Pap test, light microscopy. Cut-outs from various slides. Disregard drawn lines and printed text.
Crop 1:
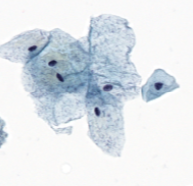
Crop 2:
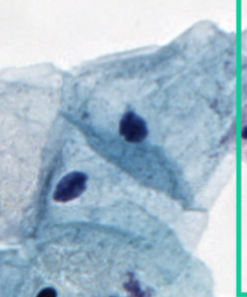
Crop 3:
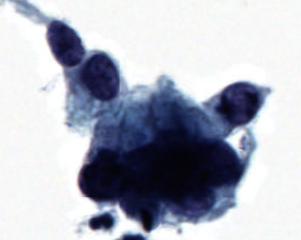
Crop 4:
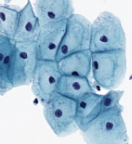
Crop 1: intermediate squamous cell(s)
Crop 2: intermediate squamous cell(s)
Crop 3: atypical endocervical cells, favor neoplastic
Crop 4: intermediate squamous cell(s)